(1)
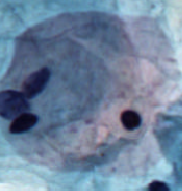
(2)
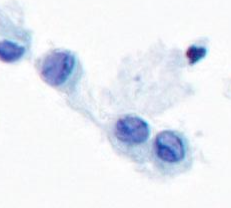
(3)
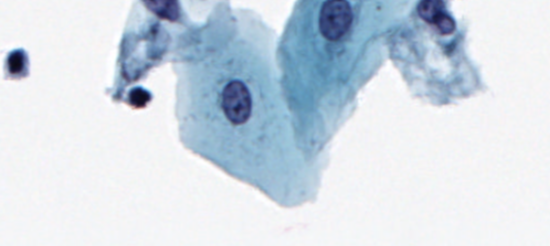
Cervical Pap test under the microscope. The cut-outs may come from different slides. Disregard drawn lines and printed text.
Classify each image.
Image 1: superficial squamous cell(s)
Image 2: histiocyte(s)
Image 3: intermediate squamous cell(s)